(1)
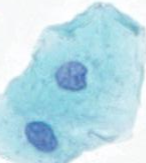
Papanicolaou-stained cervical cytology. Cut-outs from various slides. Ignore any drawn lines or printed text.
Intermediate squamous cell(s). Category: normal cellular component.
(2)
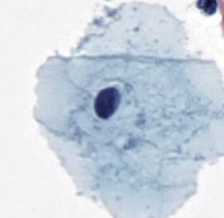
The finding here is intermediate squamous cell(s).